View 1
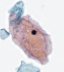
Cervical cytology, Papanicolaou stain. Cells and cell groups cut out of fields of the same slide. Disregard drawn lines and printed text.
{"finding": "superficial squamous cell(s)", "category": "normal cellular component"}
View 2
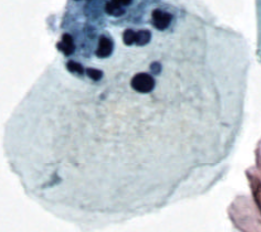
{"finding": "intermediate squamous cell(s)", "category": "normal cellular component"}
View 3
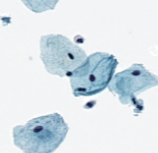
{"finding": "intermediate squamous cell(s)", "category": "normal cellular component"}
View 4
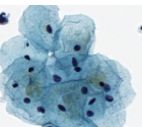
{"finding": "intermediate squamous cell(s)", "category": "normal cellular component"}
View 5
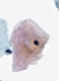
{"finding": "superficial squamous cell(s)", "category": "normal cellular component"}